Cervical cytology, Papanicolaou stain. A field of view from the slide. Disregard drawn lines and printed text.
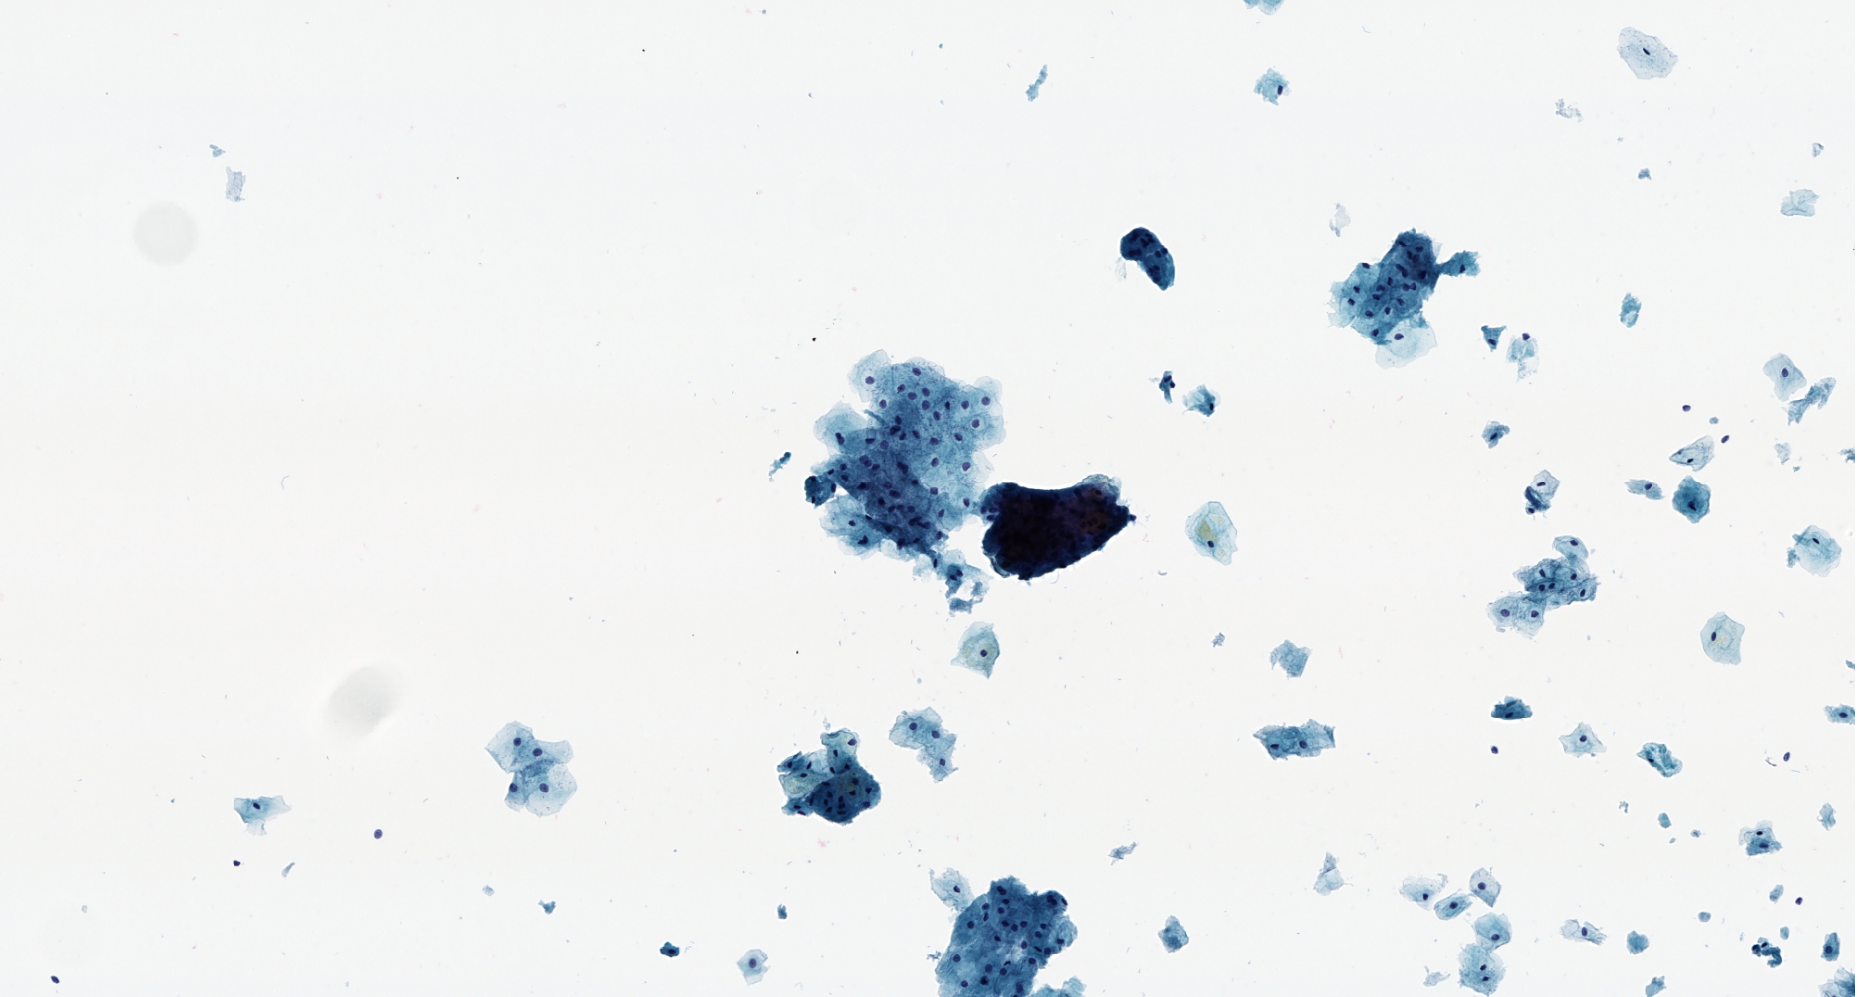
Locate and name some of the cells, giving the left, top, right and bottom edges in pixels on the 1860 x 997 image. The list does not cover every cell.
- left=479, top=699, right=592, bottom=824: intermediate squamous cell(s)
- left=780, top=320, right=1004, bottom=585: intermediate squamous cell(s)